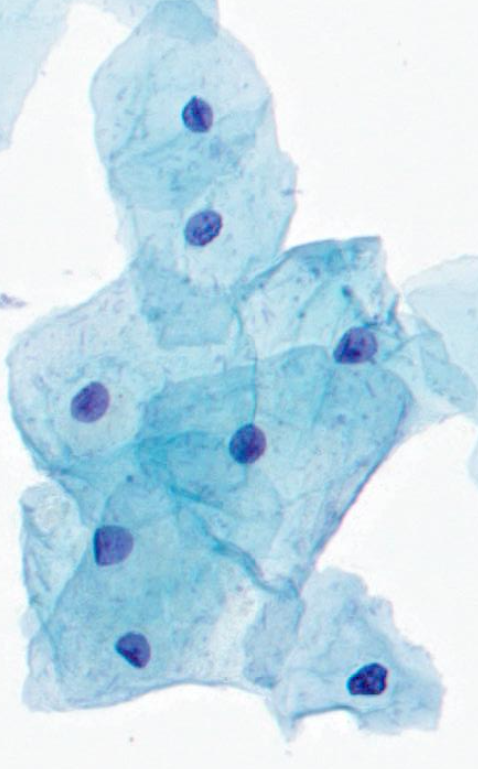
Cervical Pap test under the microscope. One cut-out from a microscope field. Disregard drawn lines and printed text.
Seen here: intermediate squamous cell(s) (category: normal cellular component).